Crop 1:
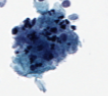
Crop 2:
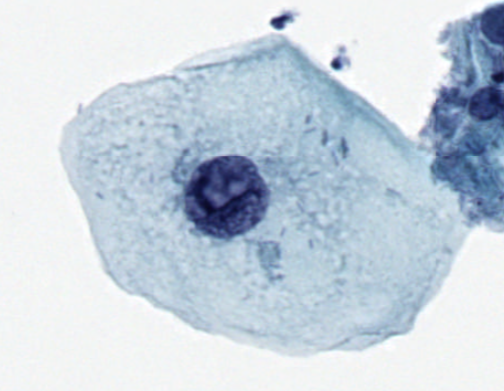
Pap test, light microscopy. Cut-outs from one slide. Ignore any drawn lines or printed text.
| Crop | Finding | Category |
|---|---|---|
| 1 | neutrophil(s) | - |
| 2 | ASC-US | epithelial cell abnormality, squamous |